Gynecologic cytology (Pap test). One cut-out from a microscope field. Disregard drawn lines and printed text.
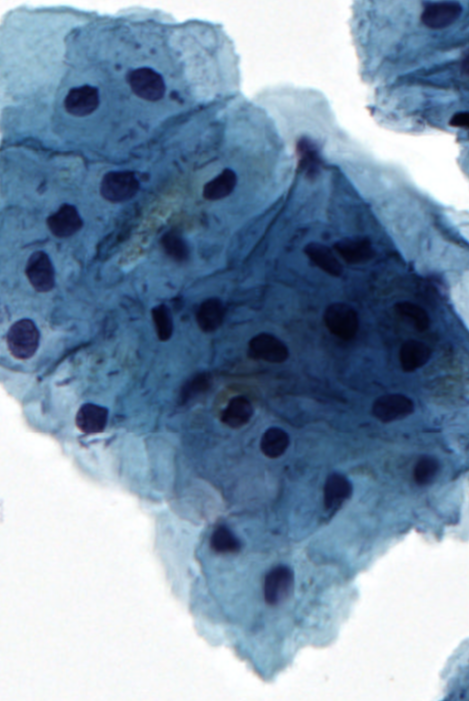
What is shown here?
Intermediate squamous cell(s).